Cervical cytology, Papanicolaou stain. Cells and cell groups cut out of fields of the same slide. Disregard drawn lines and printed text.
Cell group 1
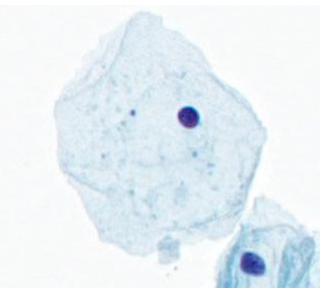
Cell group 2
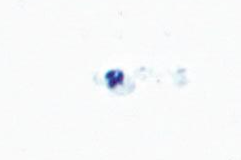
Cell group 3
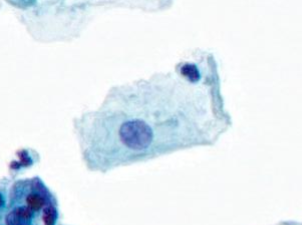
Cell group 1: superficial squamous cell(s)
Cell group 2: neutrophil(s)
Cell group 3: intermediate squamous cell(s)